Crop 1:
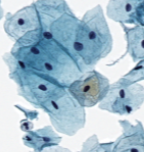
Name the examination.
Cervical Pap test under the microscope.
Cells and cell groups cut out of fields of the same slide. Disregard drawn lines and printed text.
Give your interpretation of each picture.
This shows intermediate squamous cell(s).
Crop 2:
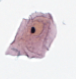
This shows superficial squamous cell(s).
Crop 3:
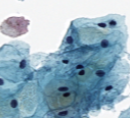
The finding here is intermediate squamous cell(s).
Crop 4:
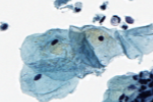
The finding here is intermediate squamous cell(s).